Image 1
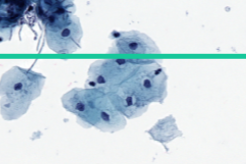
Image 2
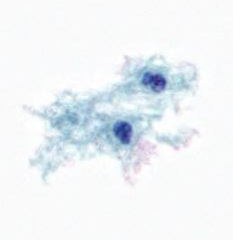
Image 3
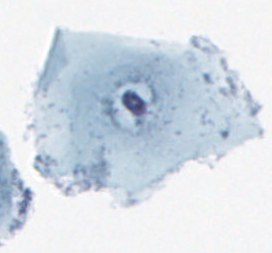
Cervical Pap test under the microscope.
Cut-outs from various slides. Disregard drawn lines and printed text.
Image 1: Candida spp.
Image 2: histiocyte(s)
Image 3: squamous cell(s) with a perinuclear halo